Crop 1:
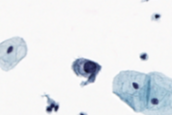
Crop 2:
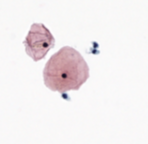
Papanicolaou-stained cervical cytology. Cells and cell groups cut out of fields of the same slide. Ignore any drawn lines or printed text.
Crop 1: LSIL
Crop 2: superficial squamous cell(s)